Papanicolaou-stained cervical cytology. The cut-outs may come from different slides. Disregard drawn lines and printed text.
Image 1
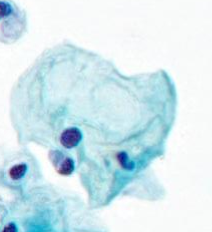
Finding: superficial squamous cell(s)
Category: normal cellular component
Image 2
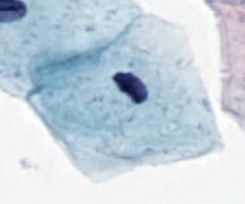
Finding: intermediate squamous cell(s)
Category: normal cellular component
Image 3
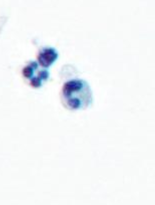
Finding: neutrophil(s)
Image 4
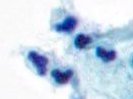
Finding: neutrophil(s)
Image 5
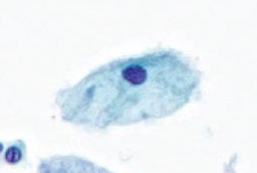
Finding: superficial squamous cell(s)
Category: normal cellular component
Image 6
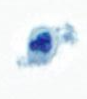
Finding: neutrophil(s)
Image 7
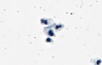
Finding: neutrophil(s)
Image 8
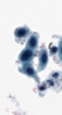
Finding: squamous metaplasia
Category: non-neoplastic finding